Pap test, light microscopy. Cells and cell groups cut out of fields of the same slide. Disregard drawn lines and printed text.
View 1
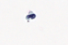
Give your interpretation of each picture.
Interpretation: neutrophil(s).
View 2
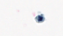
This shows neutrophil(s).
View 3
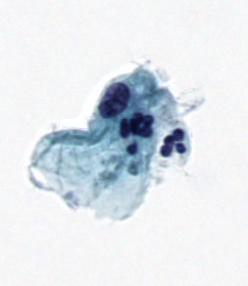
This shows intermediate squamous cell(s).
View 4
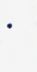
This shows neutrophil(s).
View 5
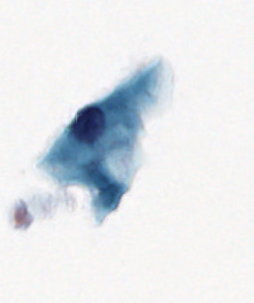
This shows intermediate squamous cell(s).